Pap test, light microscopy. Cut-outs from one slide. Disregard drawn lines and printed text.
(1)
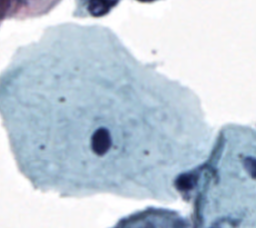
This shows superficial squamous cell(s).
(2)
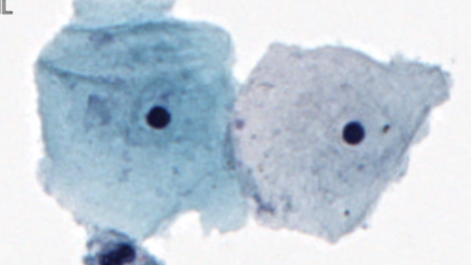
Interpretation: superficial squamous cell(s).
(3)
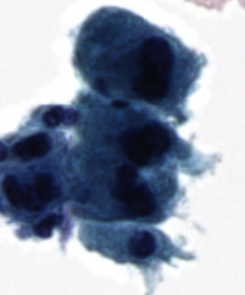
Seen here: endocervical cell(s) (category: normal cellular component).
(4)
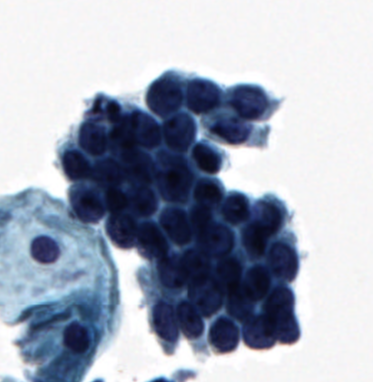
The finding here is endocervical cell(s).
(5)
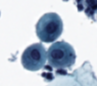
Seen here: parabasal cell(s) (category: normal cellular component).